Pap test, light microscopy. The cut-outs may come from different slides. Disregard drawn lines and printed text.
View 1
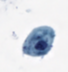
This shows atypical squamous cells of undetermined significance (ASC-US).
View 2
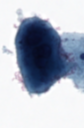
Seen here: HSV-infected cell(s) (category: organism).
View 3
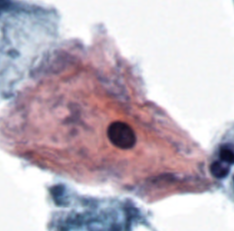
Gardnerella vaginalis.
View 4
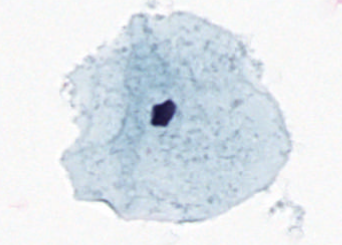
Interpretation: superficial squamous cell(s).
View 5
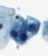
The finding here is squamous metaplasia.
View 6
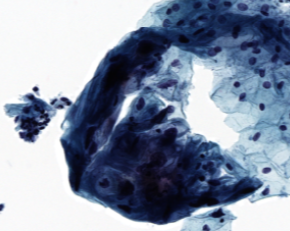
Seen here: atypical squamous cells of undetermined significance (ASC-US) (category: epithelial cell abnormality, squamous).
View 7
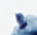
Trichomonas vaginalis.
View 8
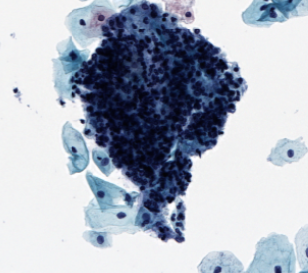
This shows polymorphonuclear neutrophil(s).